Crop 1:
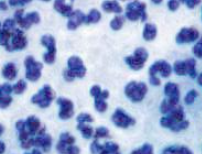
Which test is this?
Gynecologic cytology (Pap test).
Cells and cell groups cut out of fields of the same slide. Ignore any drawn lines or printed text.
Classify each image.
Interpretation: polymorphonuclear neutrophil(s).
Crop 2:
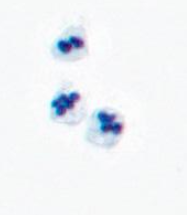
This shows polymorphonuclear neutrophil(s).
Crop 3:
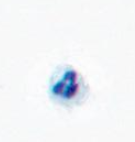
Read as polymorphonuclear neutrophil(s).
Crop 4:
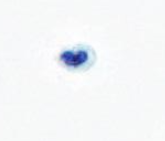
Polymorphonuclear neutrophil(s).
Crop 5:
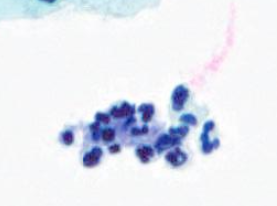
Read as polymorphonuclear neutrophil(s).
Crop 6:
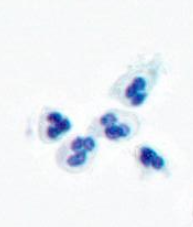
This shows polymorphonuclear neutrophil(s).